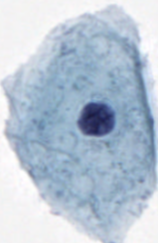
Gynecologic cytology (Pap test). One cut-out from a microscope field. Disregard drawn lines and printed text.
{"finding": "intermediate squamous cell(s)", "category": "normal cellular component"}